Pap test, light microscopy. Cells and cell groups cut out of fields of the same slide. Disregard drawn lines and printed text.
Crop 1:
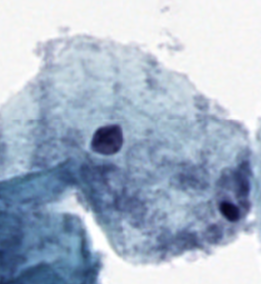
Finding: shift in flora suggestive of bacterial vaginosis
Category: organism
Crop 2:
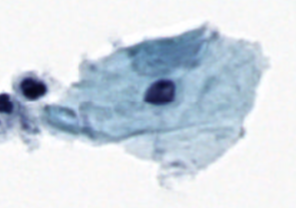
Finding: intermediate squamous cell(s)
Category: normal cellular component
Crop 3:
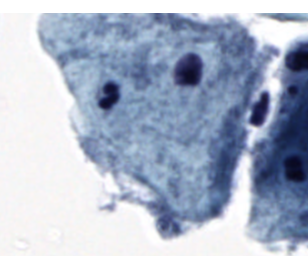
Finding: shift in flora suggestive of bacterial vaginosis
Category: organism
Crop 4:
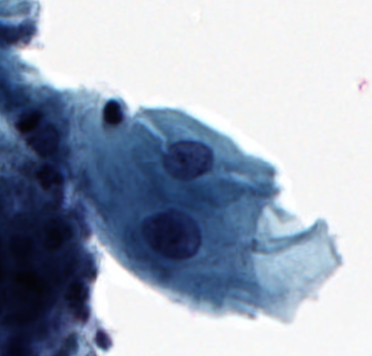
Finding: ASC-US
Category: epithelial cell abnormality, squamous
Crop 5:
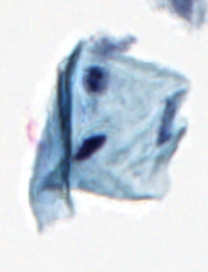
Finding: superficial squamous cell(s)
Category: normal cellular component
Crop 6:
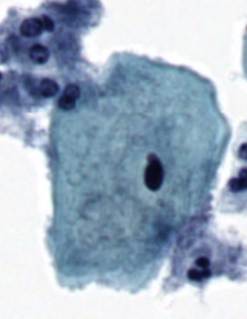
Finding: superficial squamous cell(s)
Category: normal cellular component